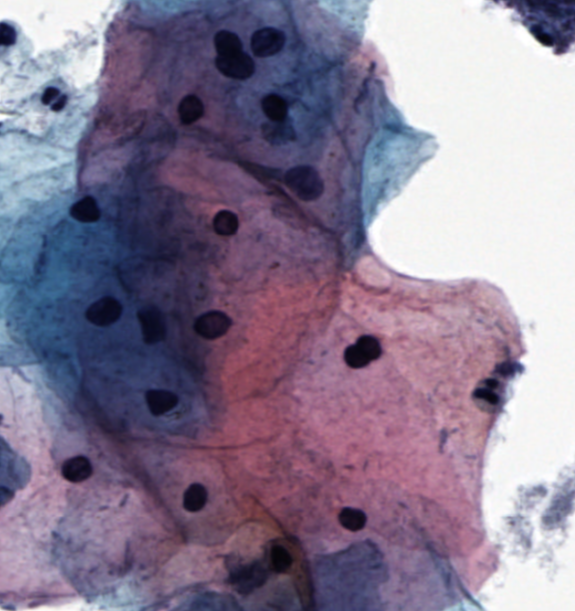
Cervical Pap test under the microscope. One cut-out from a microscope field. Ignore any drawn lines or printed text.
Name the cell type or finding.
Seen here: superficial squamous cell(s) (category: normal cellular component).